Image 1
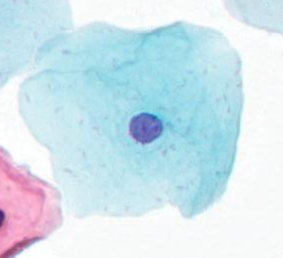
Papanicolaou-stained cervical cytology.
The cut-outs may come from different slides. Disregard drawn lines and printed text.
{"finding": "intermediate squamous cell(s)", "category": "normal cellular component"}
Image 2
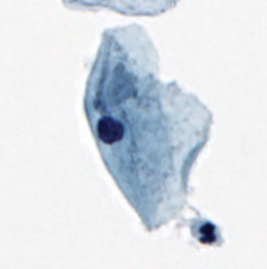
{"finding": "superficial squamous cell(s)", "category": "normal cellular component"}
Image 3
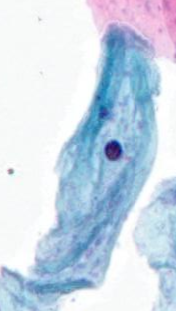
{"finding": "superficial squamous cell(s)", "category": "normal cellular component"}
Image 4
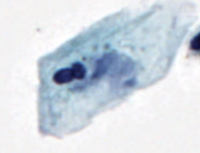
{"finding": "superficial squamous cell(s)", "category": "normal cellular component"}
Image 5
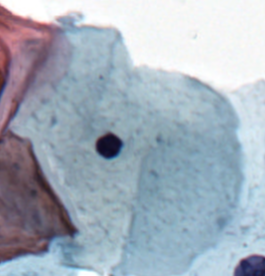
{"finding": "superficial squamous cell(s)", "category": "normal cellular component"}
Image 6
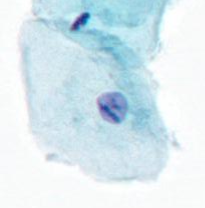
{"finding": "intermediate squamous cell(s)", "category": "normal cellular component"}